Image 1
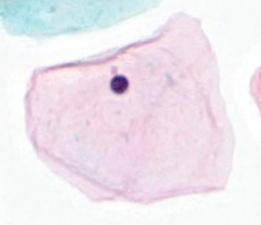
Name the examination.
Gynecologic cytology (Pap test).
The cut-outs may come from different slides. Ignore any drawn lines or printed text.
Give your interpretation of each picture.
Superficial squamous cell(s).
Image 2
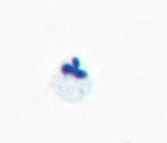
This shows neutrophil(s).
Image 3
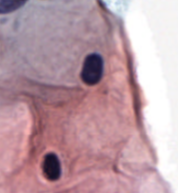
Seen here: superficial squamous cell(s) (category: normal cellular component).
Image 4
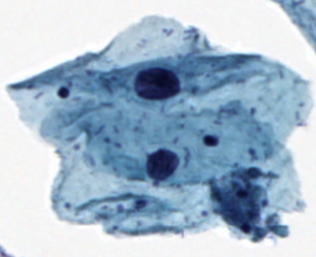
Intermediate squamous cell(s). Category: normal cellular component.
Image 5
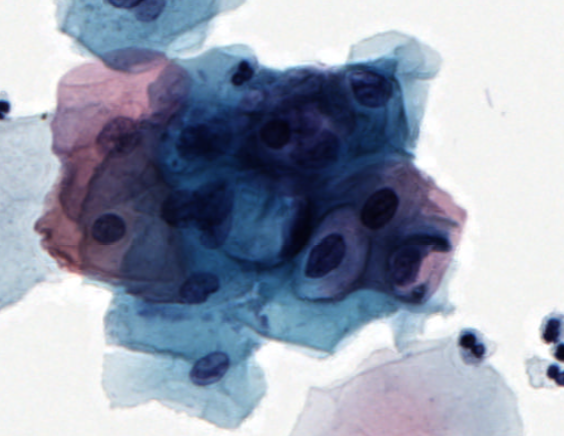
Interpretation: atypical squamous cells of undetermined significance (ASC-US).